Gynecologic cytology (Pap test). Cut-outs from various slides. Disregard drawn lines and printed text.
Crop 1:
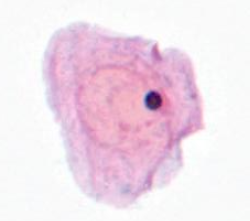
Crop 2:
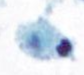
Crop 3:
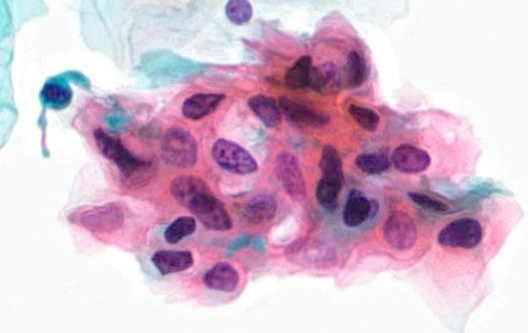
Crop 1: superficial squamous cell(s)
Crop 2: Trichomonas vaginalis
Crop 3: ASC-H